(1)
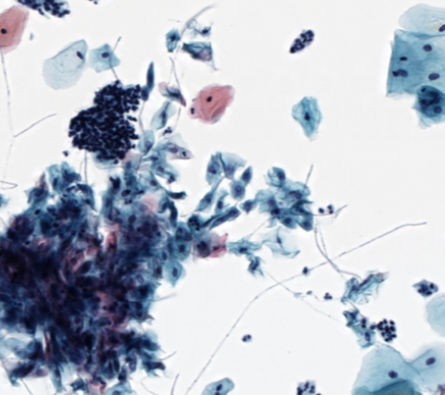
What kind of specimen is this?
Cervical Pap test under the microscope.
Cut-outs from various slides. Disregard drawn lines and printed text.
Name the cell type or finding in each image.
Seen here: fungal organisms morphologically consistent with Candida spp. (category: organism).
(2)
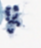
Interpretation: neutrophil(s).